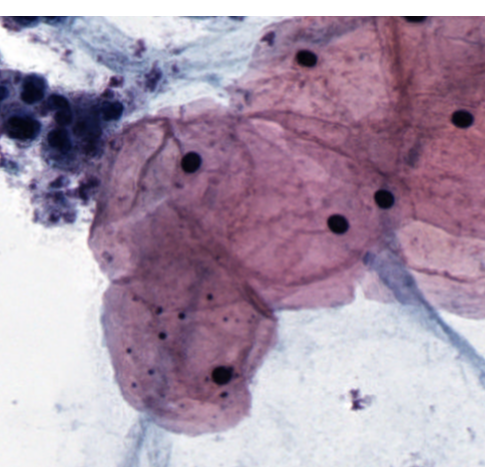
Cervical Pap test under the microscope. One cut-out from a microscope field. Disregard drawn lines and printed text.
Read as superficial squamous cell(s).